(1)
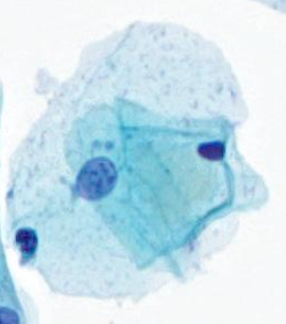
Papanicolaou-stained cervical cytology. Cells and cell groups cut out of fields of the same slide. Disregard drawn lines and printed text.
Intermediate squamous cell(s). Category: normal cellular component.
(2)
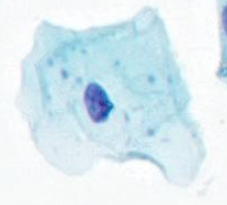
Read as intermediate squamous cell(s).
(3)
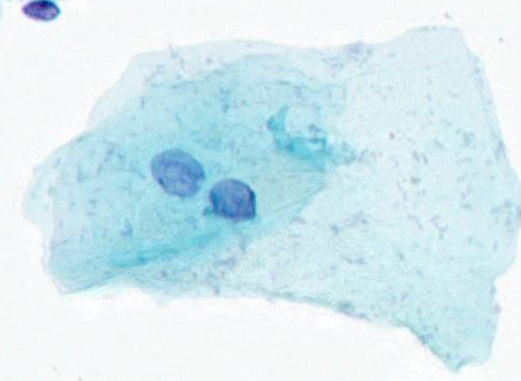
Interpretation: intermediate squamous cell(s).